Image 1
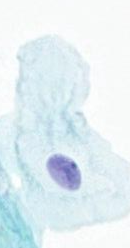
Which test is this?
Cervical Pap test under the microscope.
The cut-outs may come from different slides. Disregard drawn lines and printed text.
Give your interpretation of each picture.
Intermediate squamous cell(s).
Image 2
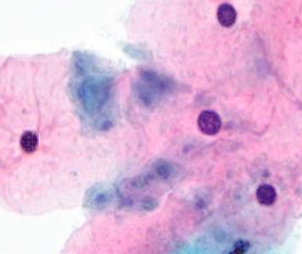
Seen here: Trichomonas vaginalis (category: organism).
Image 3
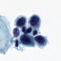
Interpretation: high-grade squamous intraepithelial lesion (HSIL).
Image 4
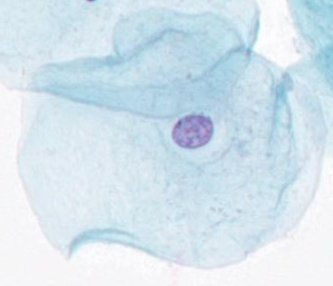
The finding here is intermediate squamous cell(s).
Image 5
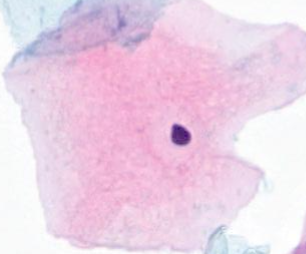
The finding here is superficial squamous cell(s).